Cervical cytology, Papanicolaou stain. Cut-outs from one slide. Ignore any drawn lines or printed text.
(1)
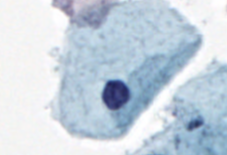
Finding: intermediate squamous cell(s)
Category: normal cellular component
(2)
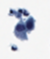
Finding: squamous metaplasia
Category: non-neoplastic finding
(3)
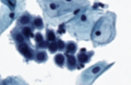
Finding: squamous metaplasia
Category: non-neoplastic finding